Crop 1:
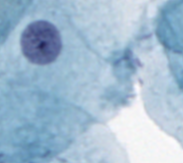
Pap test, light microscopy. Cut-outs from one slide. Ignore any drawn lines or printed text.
Intermediate squamous cell(s). Category: normal cellular component.
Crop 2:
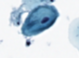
Read as parabasal cell(s).
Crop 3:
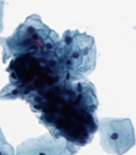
Read as squamous cell(s) with repair.
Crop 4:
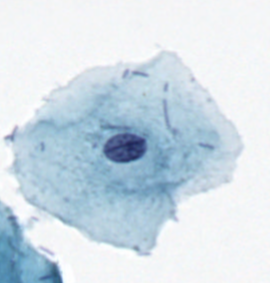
The finding here is intermediate squamous cell(s).
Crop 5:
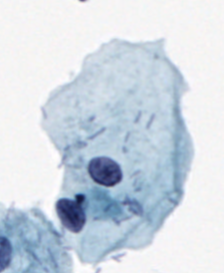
Intermediate squamous cell(s). Category: normal cellular component.
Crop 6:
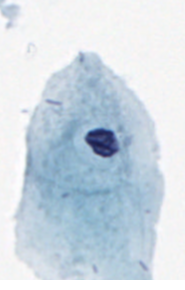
Intermediate squamous cell(s). Category: normal cellular component.
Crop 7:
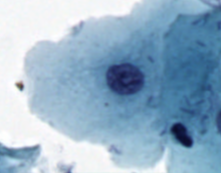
Intermediate squamous cell(s).
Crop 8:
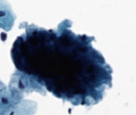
Endocervical glandular cell(s). Category: normal cellular component.